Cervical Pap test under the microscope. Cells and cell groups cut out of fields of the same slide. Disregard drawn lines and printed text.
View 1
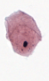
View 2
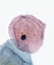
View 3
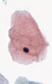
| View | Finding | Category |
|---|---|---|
| 1 | superficial squamous cell(s) | normal cellular component |
| 2 | superficial squamous cell(s) | normal cellular component |
| 3 | superficial squamous cell(s) | normal cellular component |